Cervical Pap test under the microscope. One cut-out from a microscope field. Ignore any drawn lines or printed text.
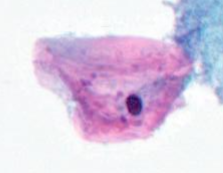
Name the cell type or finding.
This shows superficial squamous cell(s).